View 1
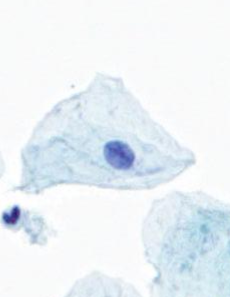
Gynecologic cytology (Pap test).
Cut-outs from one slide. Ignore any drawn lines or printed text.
Finding: intermediate squamous cell(s)
Category: normal cellular component
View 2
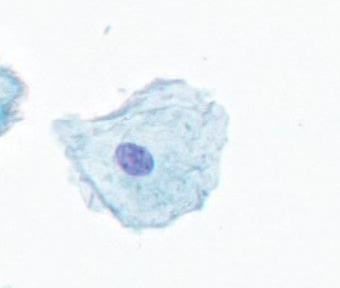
Finding: intermediate squamous cell(s)
Category: normal cellular component
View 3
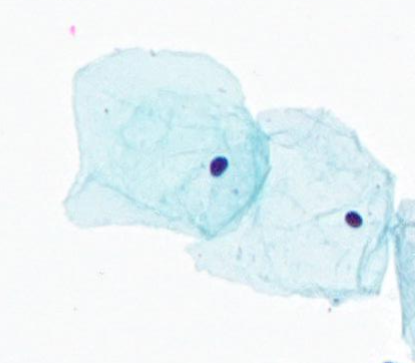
Finding: superficial squamous cell(s)
Category: normal cellular component
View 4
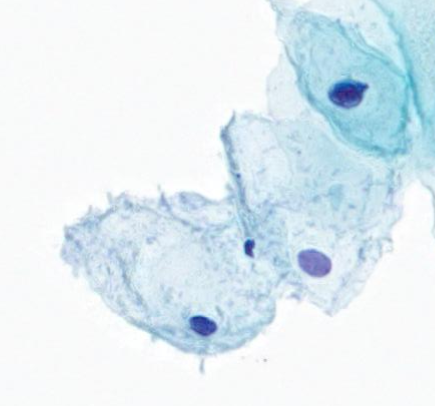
Finding: intermediate squamous cell(s)
Category: normal cellular component